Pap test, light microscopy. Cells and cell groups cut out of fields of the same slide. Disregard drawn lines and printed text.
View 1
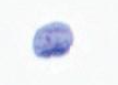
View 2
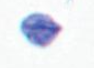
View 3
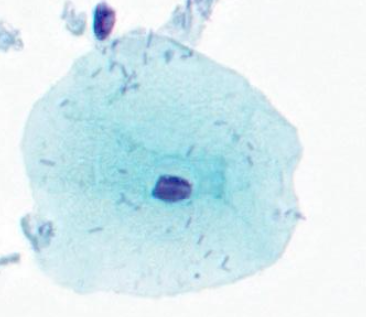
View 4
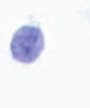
View 1: lymphocyte(s)
View 2: lymphocyte(s)
View 3: superficial squamous cell(s)
View 4: lymphocyte(s)